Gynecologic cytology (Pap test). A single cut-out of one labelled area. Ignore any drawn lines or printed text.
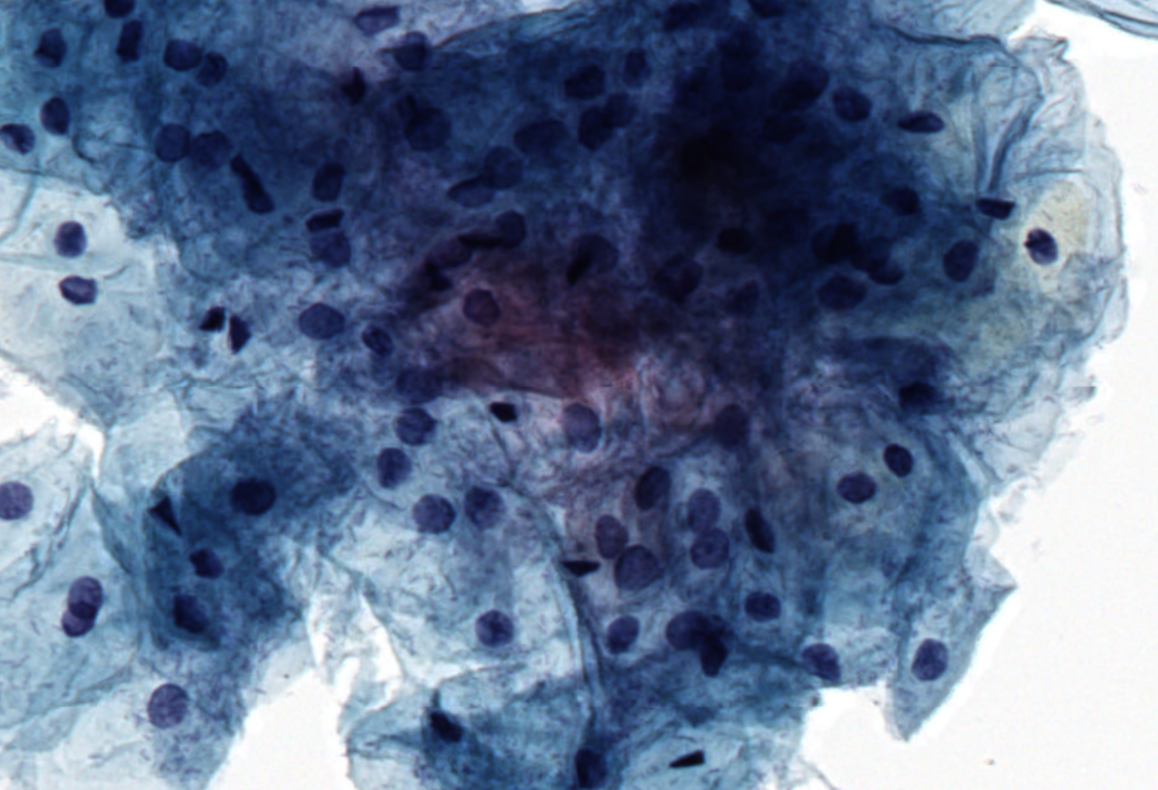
Gardnerella vaginalis. Category: organism.